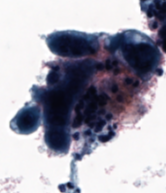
Papanicolaou-stained cervical cytology.
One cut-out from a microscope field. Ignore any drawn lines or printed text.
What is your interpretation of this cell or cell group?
Seen here: cell(s) infected with herpes simplex virus (HSV) (category: organism).